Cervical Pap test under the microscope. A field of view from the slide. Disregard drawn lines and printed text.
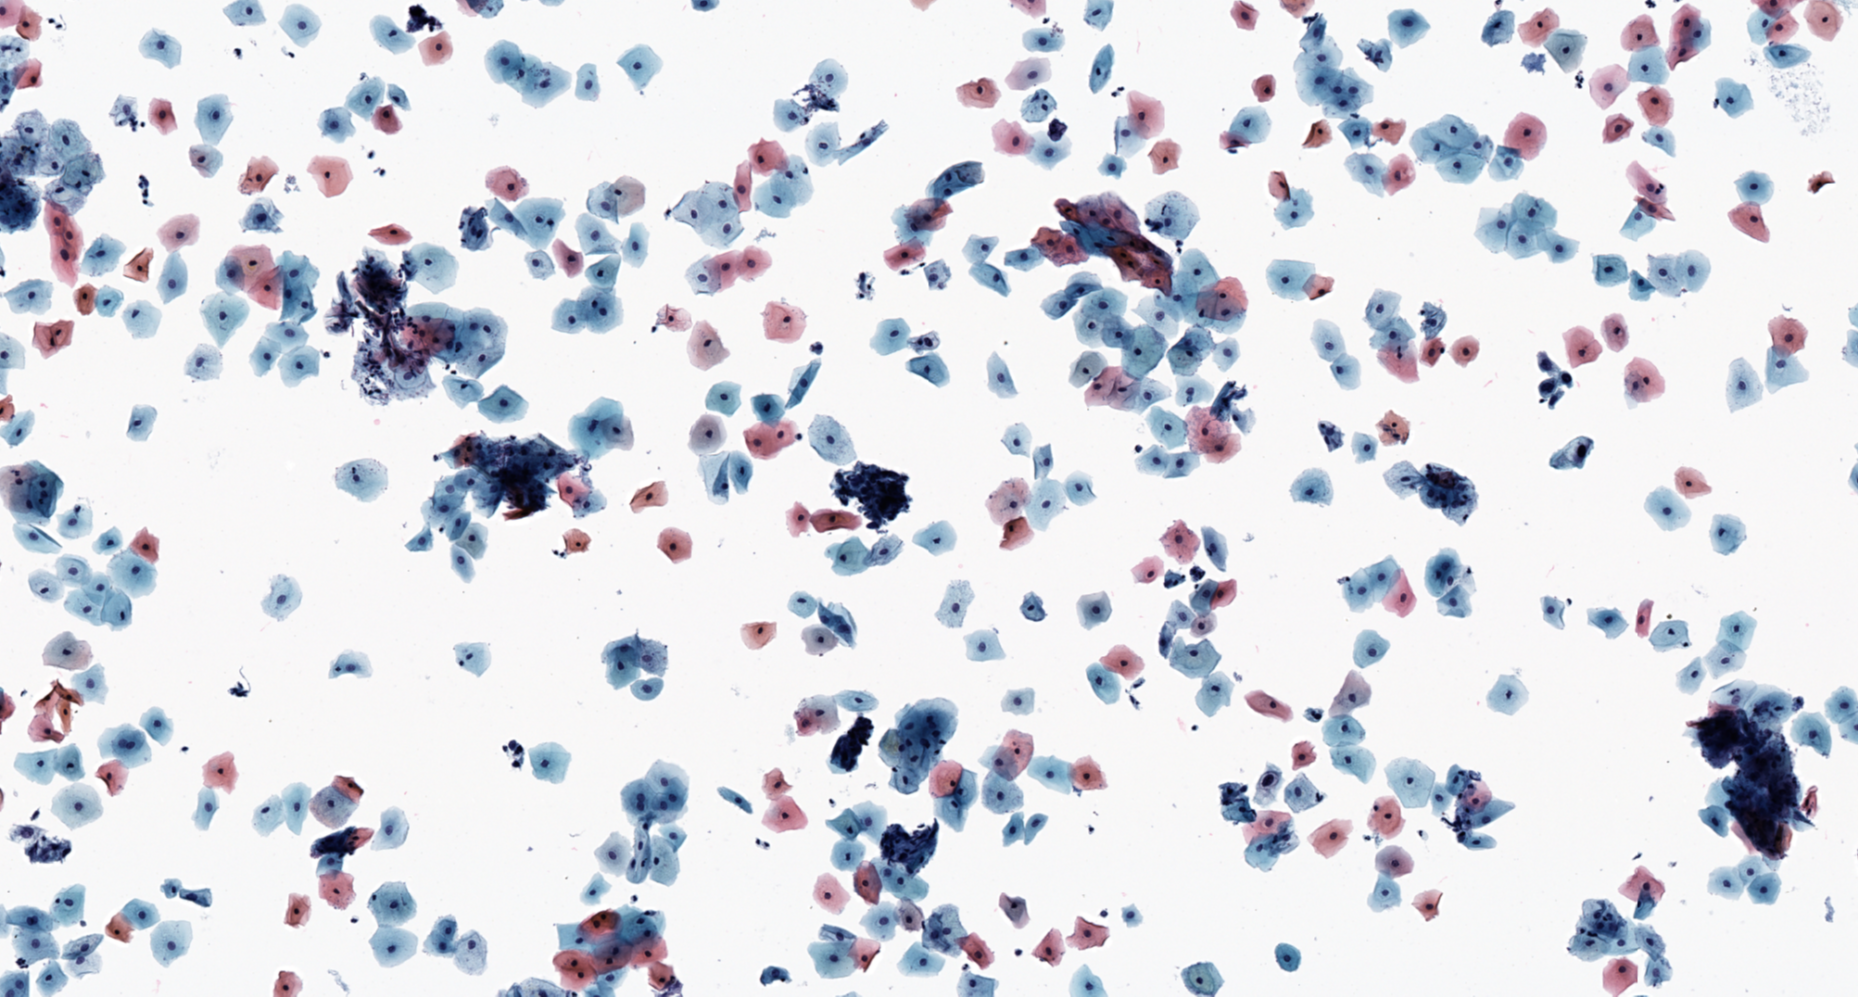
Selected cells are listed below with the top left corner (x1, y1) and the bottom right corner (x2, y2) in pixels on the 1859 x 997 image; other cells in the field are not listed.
Endocervical cell(s) at x1=817, y1=450, x2=919, y2=535
Endocervical cell(s) at x1=827, y1=712, x2=879, y2=782